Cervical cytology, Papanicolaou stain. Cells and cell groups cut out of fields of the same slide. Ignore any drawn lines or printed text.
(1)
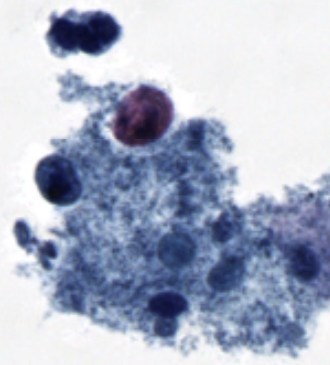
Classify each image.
Read as parabasal cell(s).
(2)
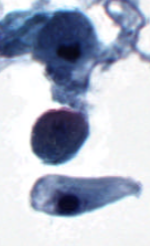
Read as parabasal cell(s).
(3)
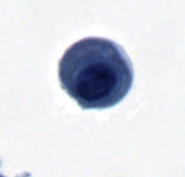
Seen here: parabasal cell(s) (category: normal cellular component).